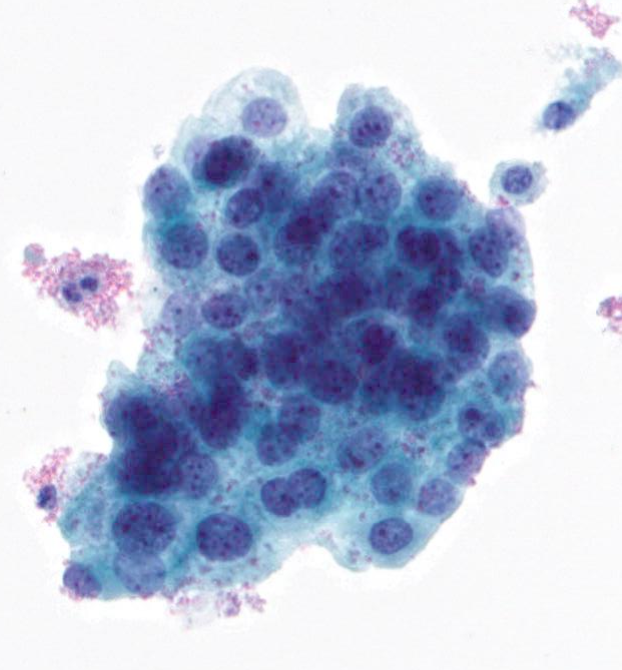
Cervical cytology, Papanicolaou stain.
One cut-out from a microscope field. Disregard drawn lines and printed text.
{"finding": "squamous metaplasia", "category": "non-neoplastic finding"}